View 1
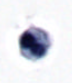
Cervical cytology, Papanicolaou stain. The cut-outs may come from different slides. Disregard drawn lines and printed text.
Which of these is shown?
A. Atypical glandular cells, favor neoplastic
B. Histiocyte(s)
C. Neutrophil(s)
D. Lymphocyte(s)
C. Neutrophil(s)
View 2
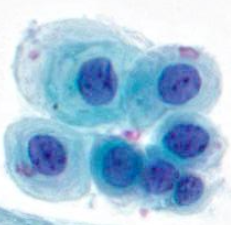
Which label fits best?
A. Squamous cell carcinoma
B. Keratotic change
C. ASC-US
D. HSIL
D. HSIL
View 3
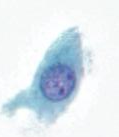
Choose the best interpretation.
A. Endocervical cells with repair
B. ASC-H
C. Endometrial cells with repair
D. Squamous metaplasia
D. Squamous metaplasia